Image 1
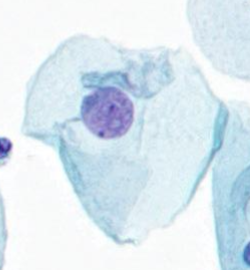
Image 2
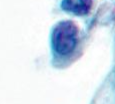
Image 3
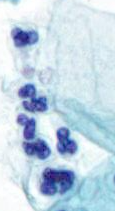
Cervical cytology, Papanicolaou stain.
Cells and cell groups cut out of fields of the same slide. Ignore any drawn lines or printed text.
{"image_1": "intermediate squamous cell(s)", "image_2": "histiocyte(s)", "image_3": "neutrophil(s)"}